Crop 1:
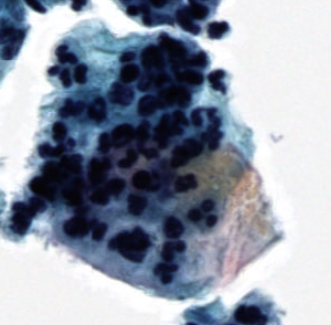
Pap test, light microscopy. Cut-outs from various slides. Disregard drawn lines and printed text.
{"finding": "lymphocyte(s)"}
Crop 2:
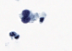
{"finding": "neutrophil(s)"}
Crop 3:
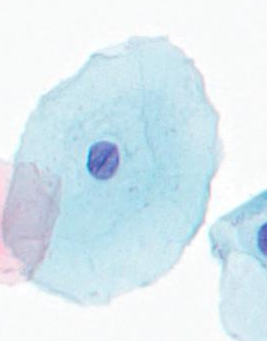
{"finding": "intermediate squamous cell(s)", "category": "normal cellular component"}
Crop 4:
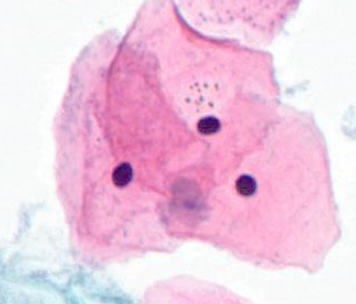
{"finding": "superficial squamous cell(s)", "category": "normal cellular component"}